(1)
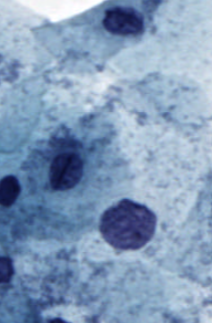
Pap test, light microscopy.
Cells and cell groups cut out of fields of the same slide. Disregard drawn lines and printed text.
Seen here: intermediate squamous cell(s) (category: normal cellular component).
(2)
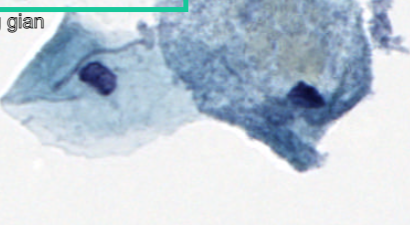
Seen here: Candida spp. (category: organism).
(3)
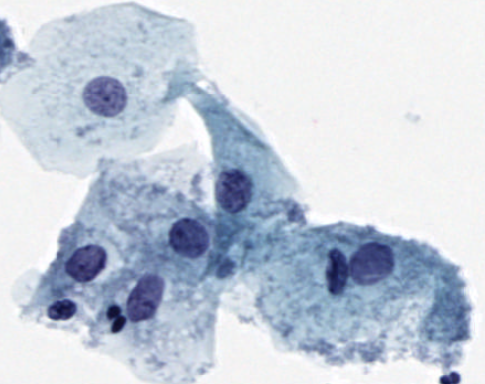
Interpretation: intermediate squamous cell(s).
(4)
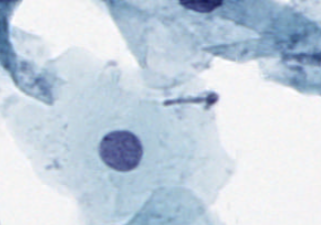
Seen here: Candida spp. (category: organism).
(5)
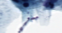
Seen here: Candida spp. (category: organism).
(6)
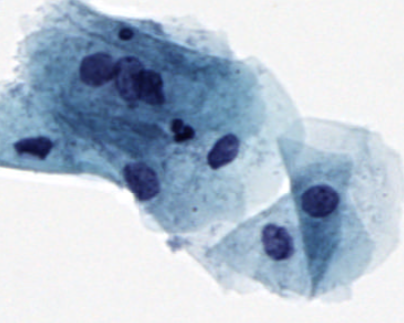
Intermediate squamous cell(s).